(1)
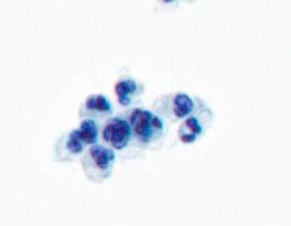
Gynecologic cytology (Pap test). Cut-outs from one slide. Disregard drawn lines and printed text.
Read as neutrophil(s).
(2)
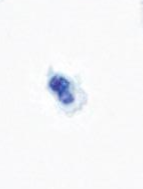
Read as neutrophil(s).
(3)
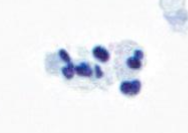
Read as neutrophil(s).